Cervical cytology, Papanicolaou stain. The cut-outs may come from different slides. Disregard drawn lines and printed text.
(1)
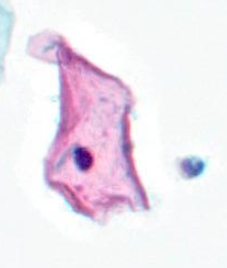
Read as superficial squamous cell(s).
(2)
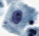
Interpretation: atypical squamous cells of undetermined significance (ASC-US).
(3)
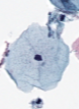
Seen here: intermediate squamous cell(s) (category: normal cellular component).